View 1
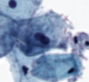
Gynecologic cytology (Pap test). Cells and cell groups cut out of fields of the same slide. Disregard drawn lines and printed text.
Finding: shift in flora suggestive of bacterial vaginosis
Category: organism
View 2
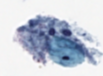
Finding: shift in flora suggestive of bacterial vaginosis
Category: organism